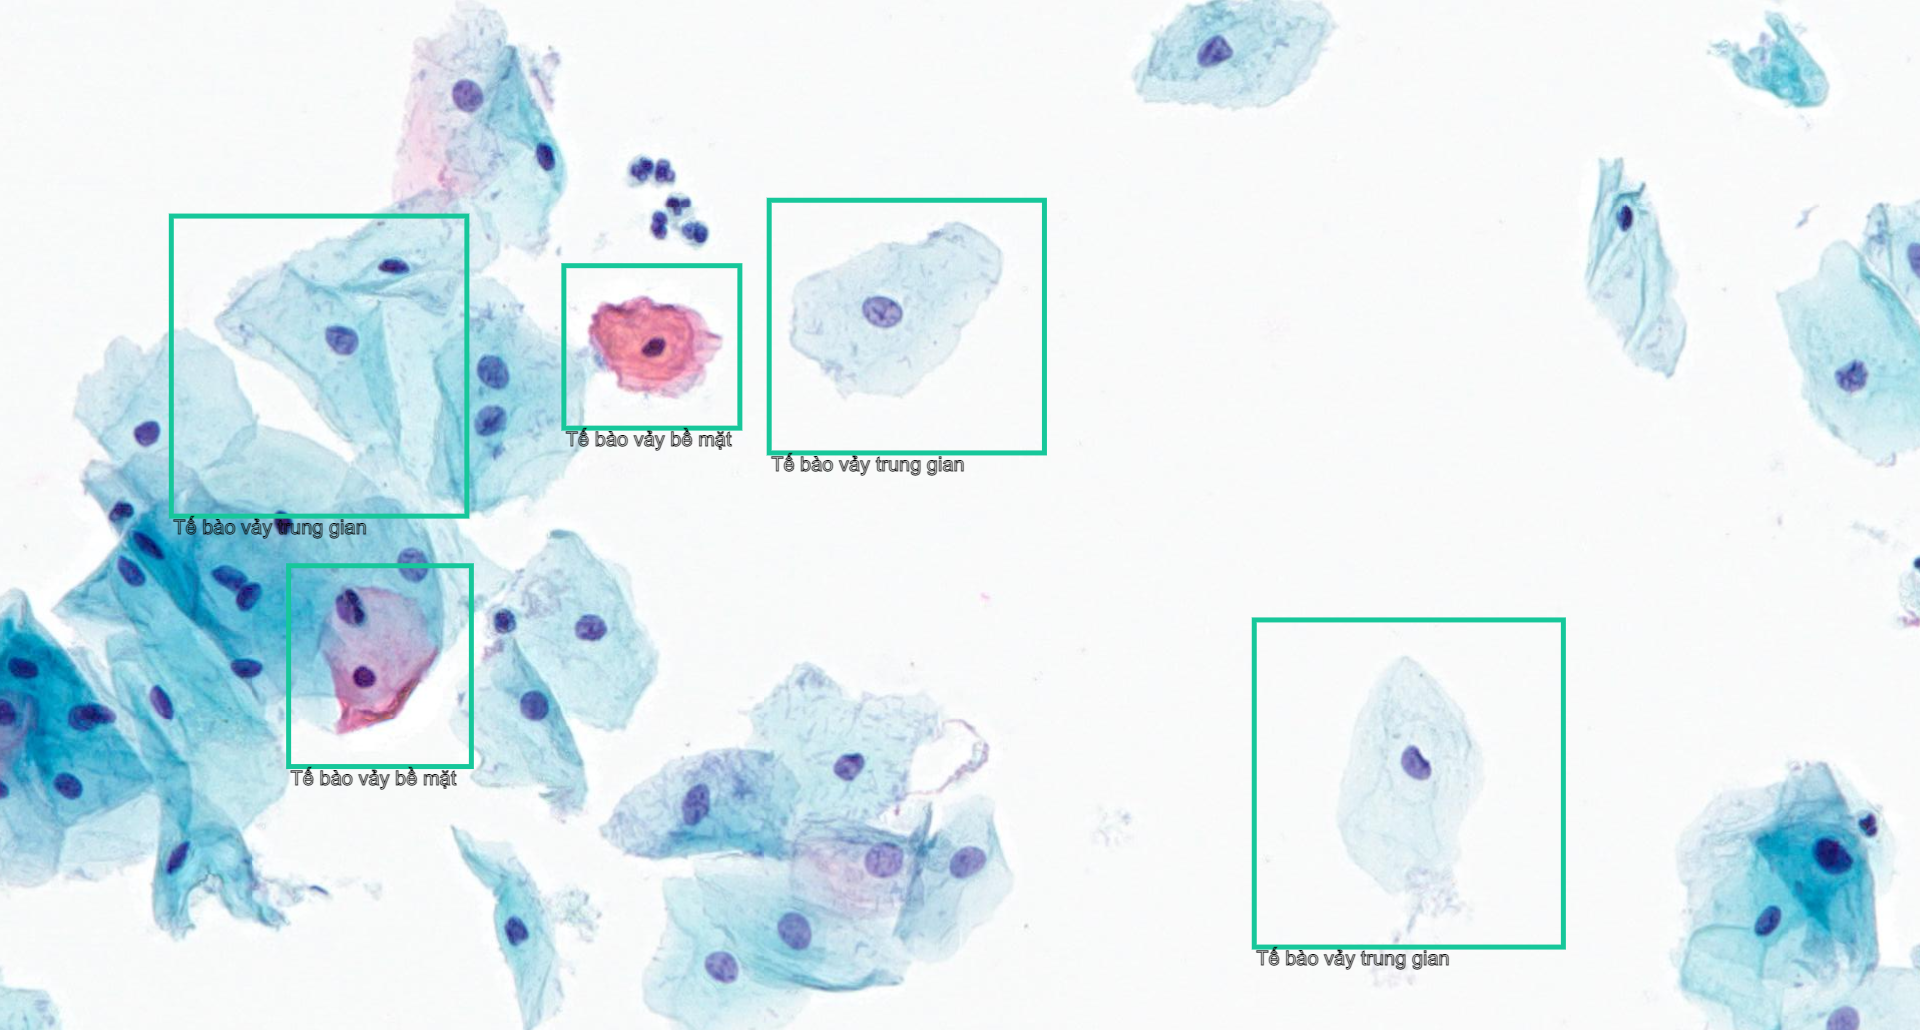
Gynecologic cytology (Pap test).
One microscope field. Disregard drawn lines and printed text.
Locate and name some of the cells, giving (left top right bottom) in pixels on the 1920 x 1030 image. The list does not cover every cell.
- (171 216 467 516): intermediate squamous cell(s)
- (289 566 471 767): superficial squamous cell(s)
- (564 266 740 428): superficial squamous cell(s)
- (602 661 1024 1030): intermediate squamous cell(s)
- (769 200 1044 453): intermediate squamous cell(s)
- (1254 620 1563 947): intermediate squamous cell(s)